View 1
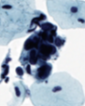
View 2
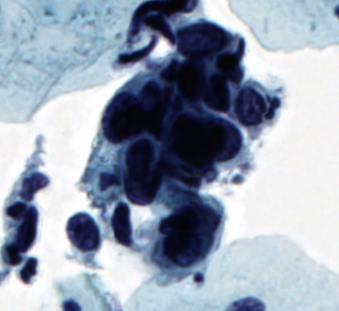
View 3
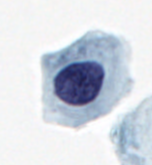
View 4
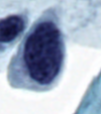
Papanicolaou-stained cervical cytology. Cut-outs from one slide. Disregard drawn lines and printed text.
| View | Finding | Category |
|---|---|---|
| 1 | HSIL | epithelial cell abnormality, squamous |
| 2 | HSIL | epithelial cell abnormality, squamous |
| 3 | HSIL | epithelial cell abnormality, squamous |
| 4 | HSIL | epithelial cell abnormality, squamous |